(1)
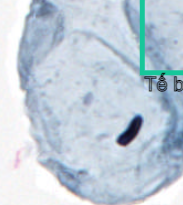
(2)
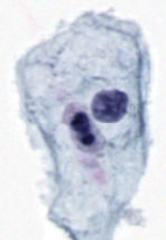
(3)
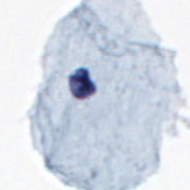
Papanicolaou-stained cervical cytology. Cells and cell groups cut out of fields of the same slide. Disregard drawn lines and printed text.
Image 1: superficial squamous cell(s)
Image 2: intermediate squamous cell(s)
Image 3: intermediate squamous cell(s)